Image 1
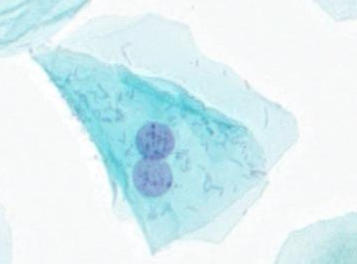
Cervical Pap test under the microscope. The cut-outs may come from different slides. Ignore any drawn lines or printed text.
{"finding": "intermediate squamous cell(s)", "category": "normal cellular component"}
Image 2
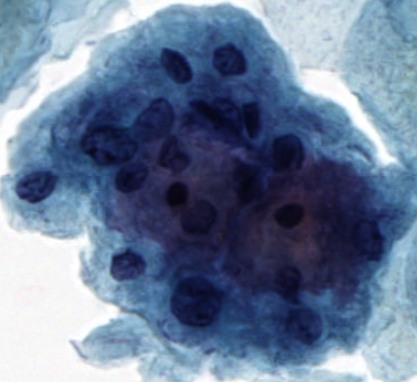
{"finding": "ASC-US", "category": "epithelial cell abnormality, squamous"}
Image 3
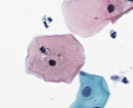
{"finding": "superficial squamous cell(s)", "category": "normal cellular component"}